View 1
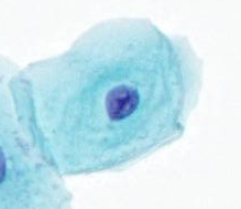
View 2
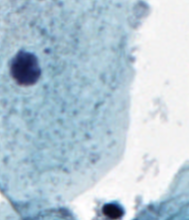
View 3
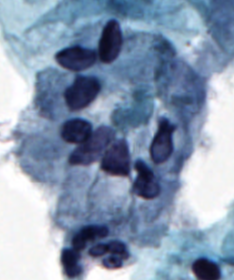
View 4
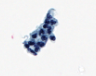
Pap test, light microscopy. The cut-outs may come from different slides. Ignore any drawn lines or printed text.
View 1: intermediate squamous cell(s)
View 2: intermediate squamous cell(s)
View 3: endocervical glandular cell(s)
View 4: neutrophil(s)